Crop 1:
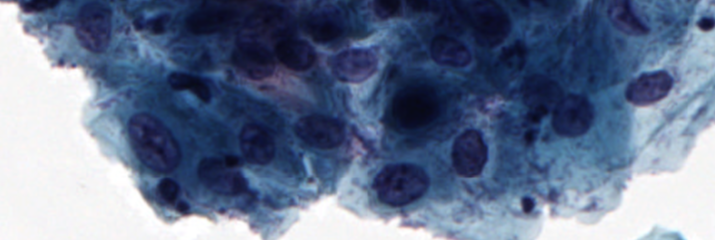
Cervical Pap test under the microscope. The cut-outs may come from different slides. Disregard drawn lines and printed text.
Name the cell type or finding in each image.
ASC-US.
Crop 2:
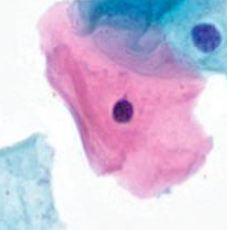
The finding here is superficial squamous cell(s).
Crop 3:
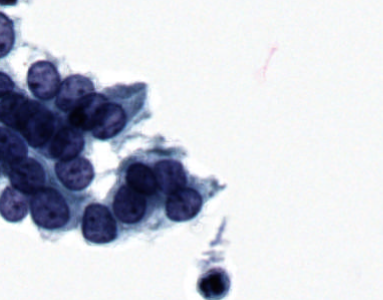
The finding here is ASC-H.